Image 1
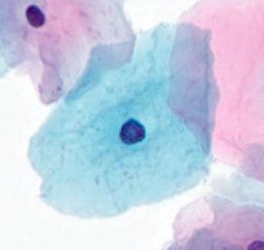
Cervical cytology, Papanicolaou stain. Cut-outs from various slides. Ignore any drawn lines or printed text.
{"finding": "superficial squamous cell(s)", "category": "normal cellular component"}
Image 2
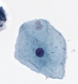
{"finding": "intermediate squamous cell(s)", "category": "normal cellular component"}
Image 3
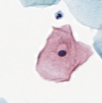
{"finding": "superficial squamous cell(s)", "category": "normal cellular component"}
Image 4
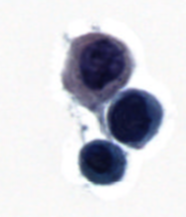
{"finding": "squamous cell carcinoma", "category": "epithelial cell abnormality, squamous"}